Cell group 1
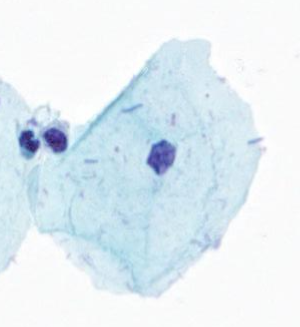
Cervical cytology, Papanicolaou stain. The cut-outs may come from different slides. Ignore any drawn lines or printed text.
Finding: intermediate squamous cell(s)
Category: normal cellular component
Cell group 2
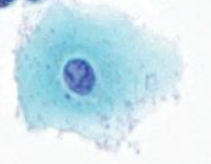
Finding: intermediate squamous cell(s)
Category: normal cellular component
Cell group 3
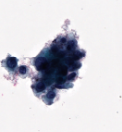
Finding: high-grade squamous intraepithelial lesion (HSIL)
Category: epithelial cell abnormality, squamous
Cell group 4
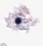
Finding: lymphocyte(s)